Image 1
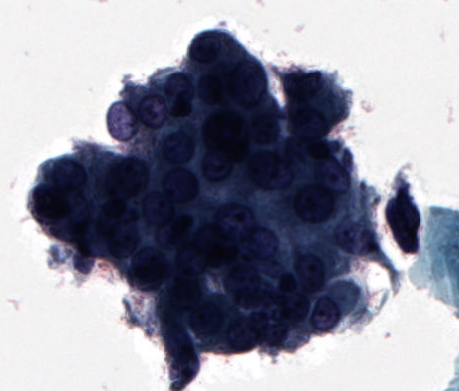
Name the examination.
Pap test, light microscopy.
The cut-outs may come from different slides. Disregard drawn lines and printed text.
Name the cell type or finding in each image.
This shows endocervical glandular cell(s).
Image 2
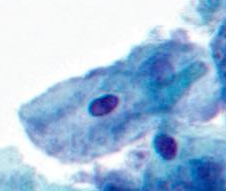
Gardnerella vaginalis (shift in flora suggestive of bacterial vaginosis). Category: organism.
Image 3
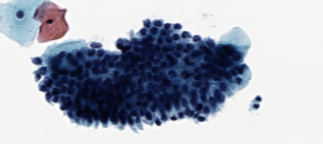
Endometrial cells.
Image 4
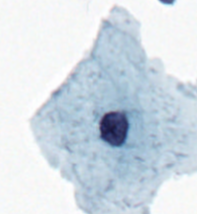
This shows intermediate squamous cell(s).